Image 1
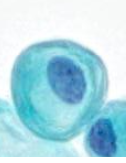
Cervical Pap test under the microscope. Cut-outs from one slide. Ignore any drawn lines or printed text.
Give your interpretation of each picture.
Interpretation: squamous metaplasia.
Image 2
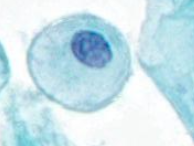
This shows squamous metaplasia.